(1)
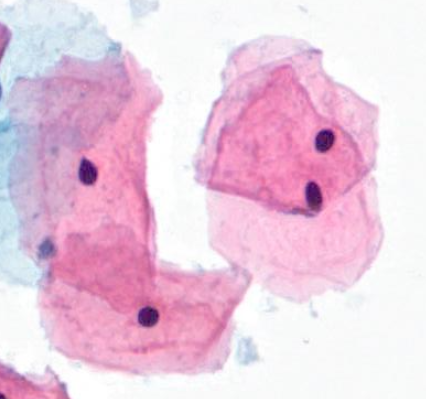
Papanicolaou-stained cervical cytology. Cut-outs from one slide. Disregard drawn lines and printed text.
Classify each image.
Superficial squamous cell(s). Category: normal cellular component.
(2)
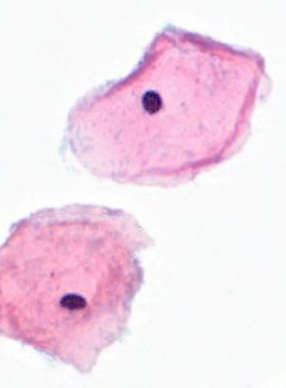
Read as superficial squamous cell(s).